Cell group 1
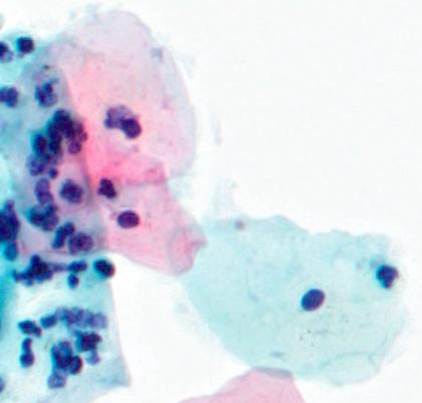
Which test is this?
Pap test, light microscopy.
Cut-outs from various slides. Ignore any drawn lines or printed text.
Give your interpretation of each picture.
Interpretation: superficial squamous cell(s).
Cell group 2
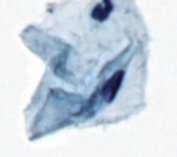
Read as superficial squamous cell(s).
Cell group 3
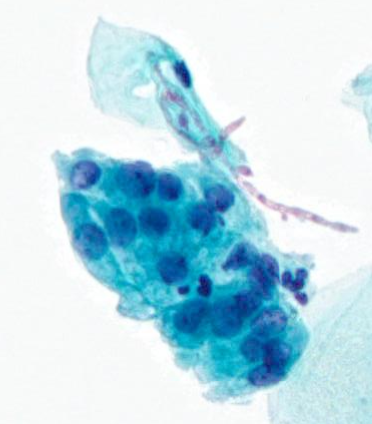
Seen here: fungal organisms morphologically consistent with Candida spp. (category: organism).
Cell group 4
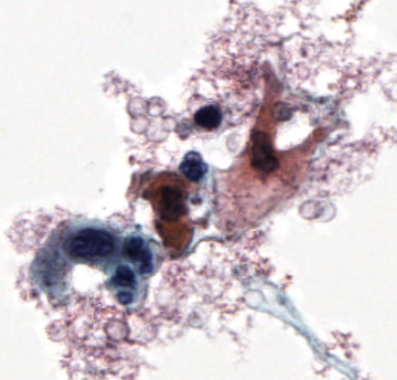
This shows high-grade squamous intraepithelial lesion (HSIL).